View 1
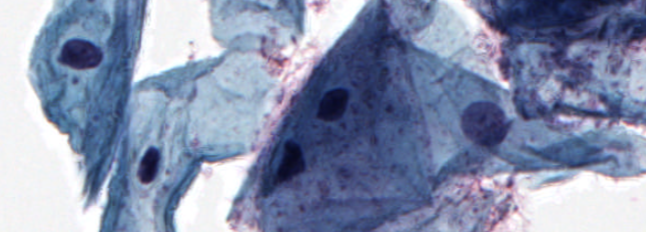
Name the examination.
Papanicolaou-stained cervical cytology.
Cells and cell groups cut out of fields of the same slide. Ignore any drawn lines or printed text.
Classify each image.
The finding here is intermediate squamous cell(s).
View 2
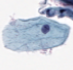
Intermediate squamous cell(s).
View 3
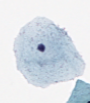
Intermediate squamous cell(s). Category: normal cellular component.
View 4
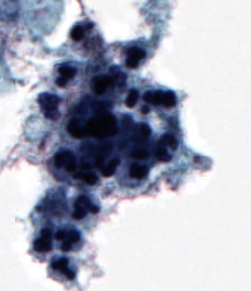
The finding here is neutrophil(s).
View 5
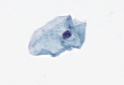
This shows intermediate squamous cell(s).